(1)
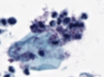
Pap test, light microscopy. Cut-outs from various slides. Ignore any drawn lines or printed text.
Finding: neutrophil(s)
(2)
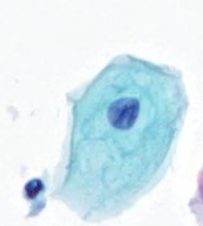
Finding: intermediate squamous cell(s)
Category: normal cellular component
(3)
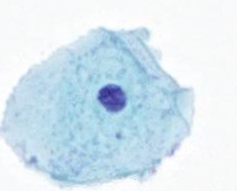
Finding: intermediate squamous cell(s)
Category: normal cellular component
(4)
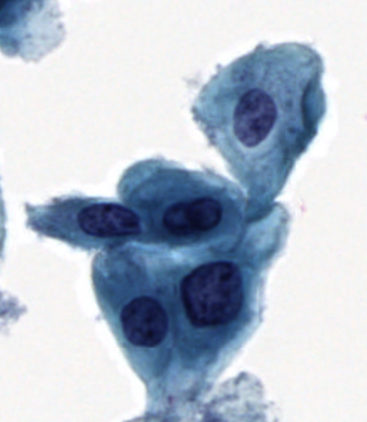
Finding: squamous metaplasia
Category: non-neoplastic finding
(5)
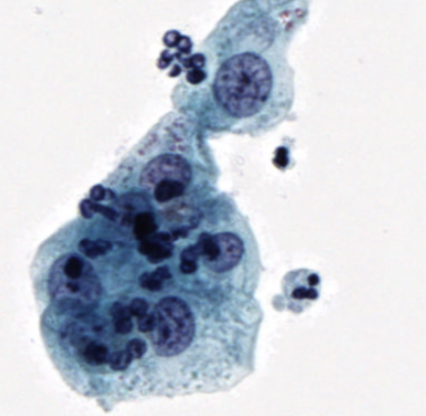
Finding: squamous metaplasia
Category: non-neoplastic finding